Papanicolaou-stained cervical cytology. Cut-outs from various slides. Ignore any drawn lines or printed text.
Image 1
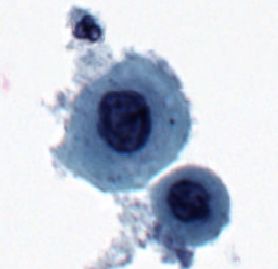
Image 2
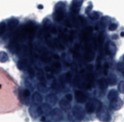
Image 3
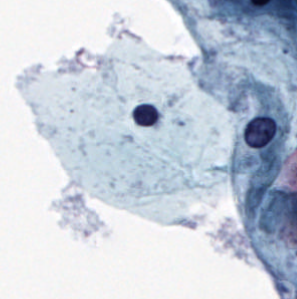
Image 1: atypical squamous cells of undetermined significance (ASC-US)
Image 2: endometrial cells
Image 3: intermediate squamous cell(s)